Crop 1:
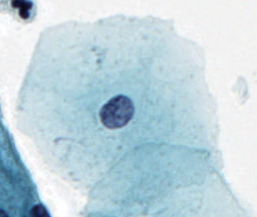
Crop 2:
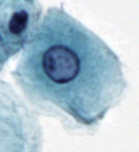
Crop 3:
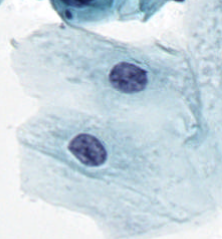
Gynecologic cytology (Pap test).
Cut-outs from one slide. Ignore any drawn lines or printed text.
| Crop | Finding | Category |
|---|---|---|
| 1 | intermediate squamous cell(s) | normal cellular component |
| 2 | intermediate squamous cell(s) | normal cellular component |
| 3 | intermediate squamous cell(s) | normal cellular component |